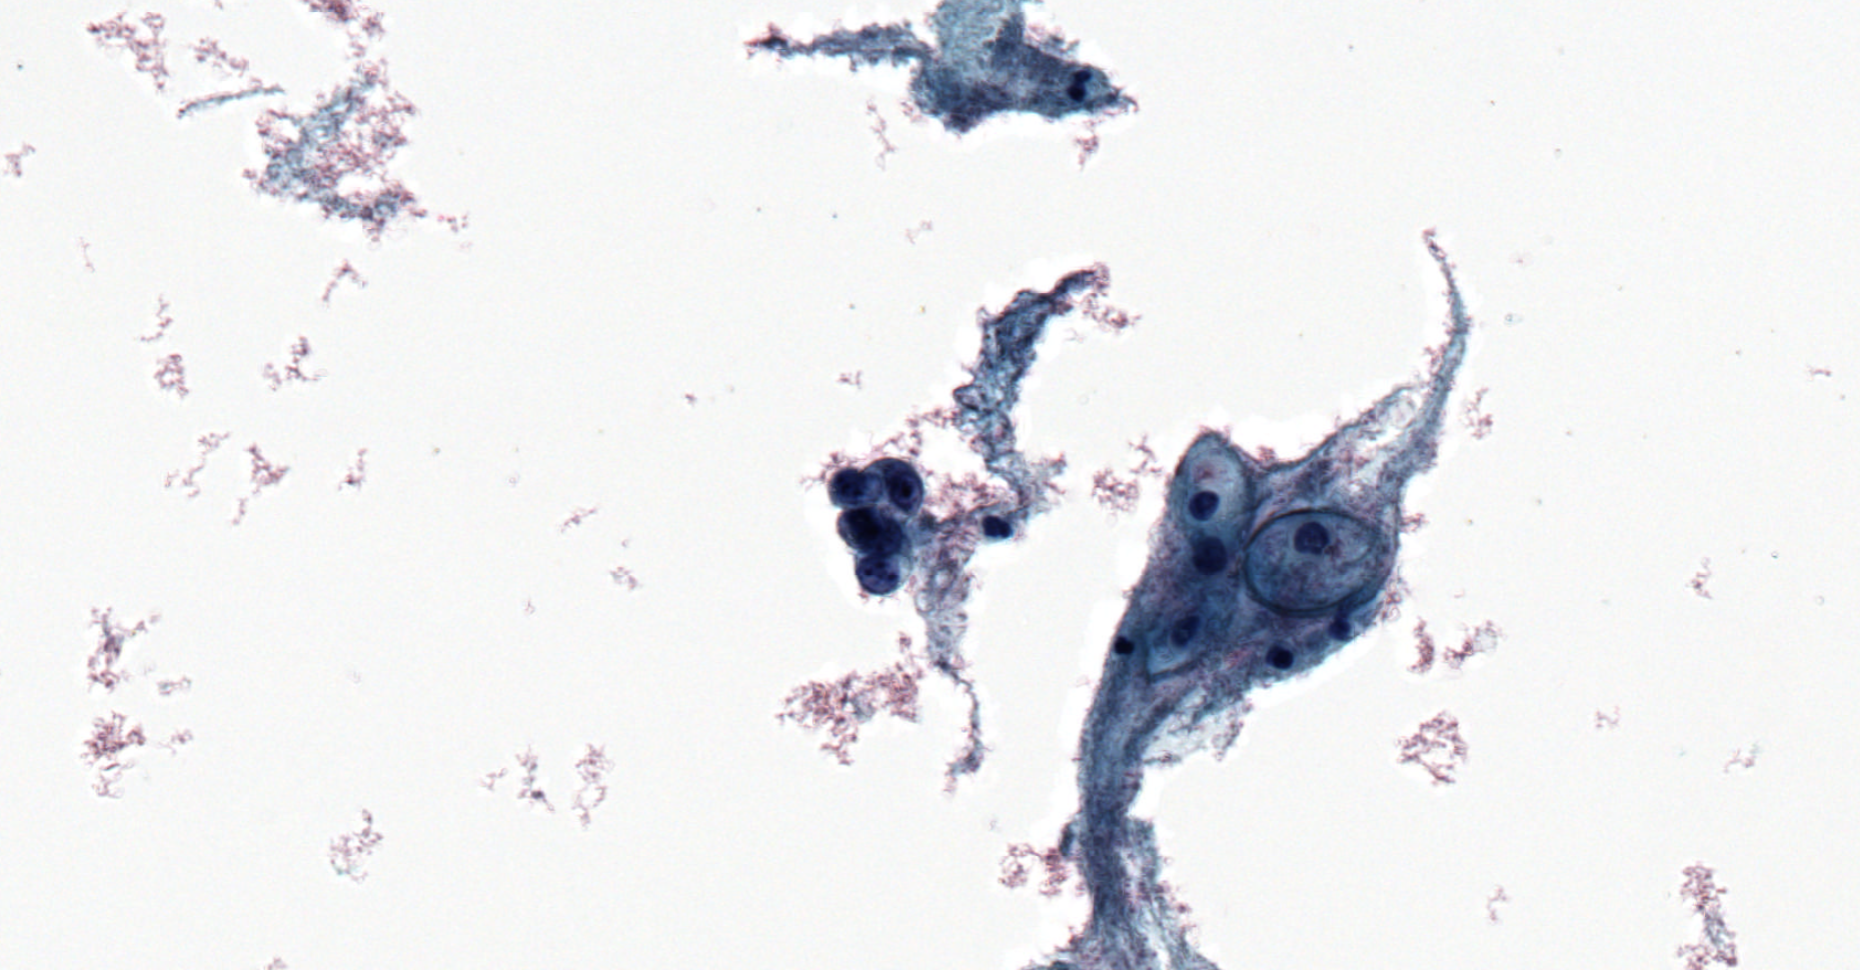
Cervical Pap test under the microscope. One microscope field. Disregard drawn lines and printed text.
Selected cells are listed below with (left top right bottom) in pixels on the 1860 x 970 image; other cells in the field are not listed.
Intermediate squamous cell(s) at (1110 395 1484 752)